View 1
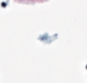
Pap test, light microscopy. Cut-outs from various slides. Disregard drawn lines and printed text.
The finding here is Trichomonas vaginalis.
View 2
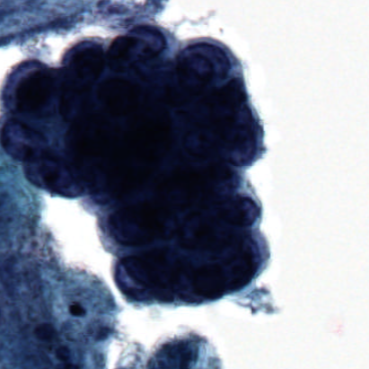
The finding here is atypical glandular cells, favor neoplastic.
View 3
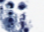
The finding here is neutrophil(s).
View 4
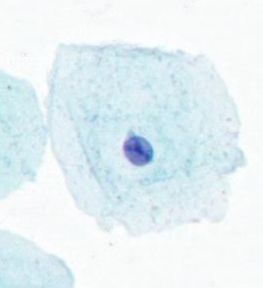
Intermediate squamous cell(s). Category: normal cellular component.